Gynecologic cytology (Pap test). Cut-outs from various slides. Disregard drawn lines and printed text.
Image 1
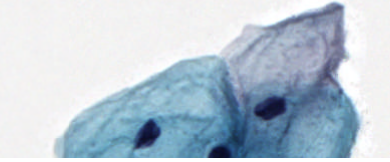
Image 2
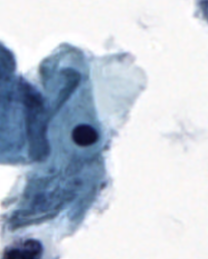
Image 1: intermediate squamous cell(s)
Image 2: superficial squamous cell(s)